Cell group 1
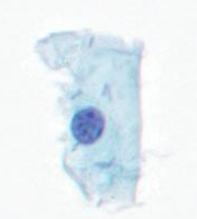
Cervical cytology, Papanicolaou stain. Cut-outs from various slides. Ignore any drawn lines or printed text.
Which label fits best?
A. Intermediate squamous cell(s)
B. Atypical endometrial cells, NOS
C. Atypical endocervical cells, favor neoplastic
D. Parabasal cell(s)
A. Intermediate squamous cell(s)
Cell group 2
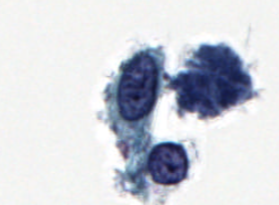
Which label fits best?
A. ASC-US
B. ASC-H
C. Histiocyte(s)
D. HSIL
D. HSIL